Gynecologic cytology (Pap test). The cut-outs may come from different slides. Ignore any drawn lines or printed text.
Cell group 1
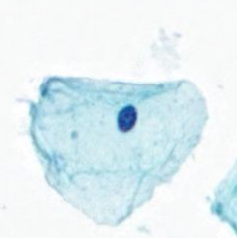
Superficial squamous cell(s). Category: normal cellular component.
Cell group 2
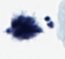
Interpretation: Actinomyces spp.